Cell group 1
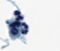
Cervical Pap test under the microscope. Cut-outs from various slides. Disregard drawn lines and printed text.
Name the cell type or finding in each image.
Polymorphonuclear neutrophil(s).
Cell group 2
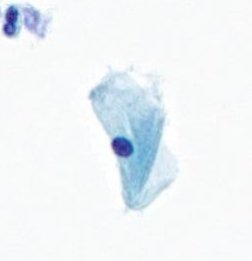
Superficial squamous cell(s).
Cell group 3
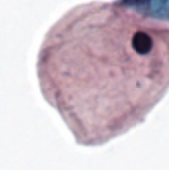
Superficial squamous cell(s). Category: normal cellular component.